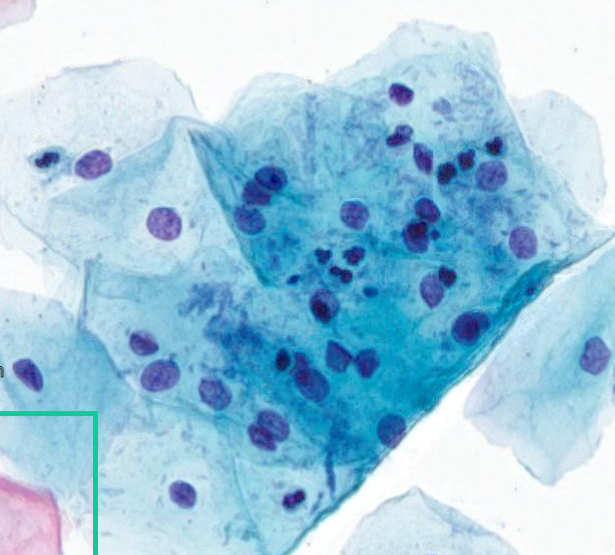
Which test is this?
Cervical cytology, Papanicolaou stain.
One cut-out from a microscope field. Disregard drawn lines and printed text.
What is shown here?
This shows intermediate squamous cell(s).